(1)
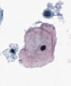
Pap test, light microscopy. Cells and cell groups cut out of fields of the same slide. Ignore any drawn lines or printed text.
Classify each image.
Seen here: superficial squamous cell(s) (category: normal cellular component).
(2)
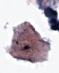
Interpretation: superficial squamous cell(s).
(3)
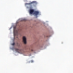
Superficial squamous cell(s). Category: normal cellular component.
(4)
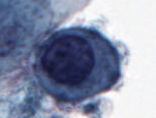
ASC-H. Category: epithelial cell abnormality, squamous.
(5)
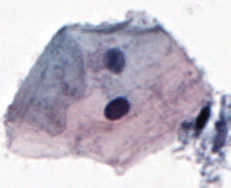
Superficial squamous cell(s). Category: normal cellular component.
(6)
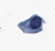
This shows ASC-H.